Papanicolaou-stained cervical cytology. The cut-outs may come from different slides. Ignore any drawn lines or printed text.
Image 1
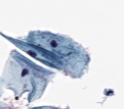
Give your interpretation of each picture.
Interpretation: intermediate squamous cell(s).
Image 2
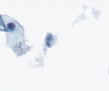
This shows Trichomonas vaginalis.
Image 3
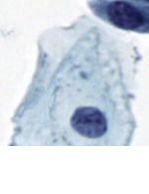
Intermediate squamous cell(s).
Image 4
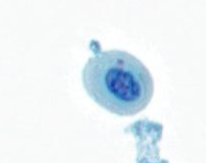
This shows parabasal cell(s).